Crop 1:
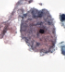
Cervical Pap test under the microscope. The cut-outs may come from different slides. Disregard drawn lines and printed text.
Finding: shift in flora suggestive of bacterial vaginosis
Category: organism
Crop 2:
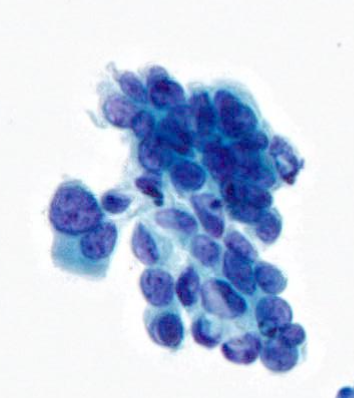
Finding: atypical endocervical cells, favor neoplastic
Category: epithelial cell abnormality, glandular
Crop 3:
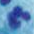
Finding: polymorphonuclear neutrophil(s)
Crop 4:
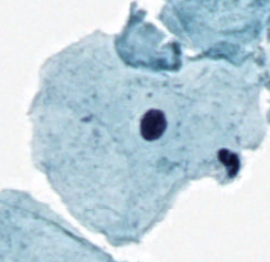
Finding: intermediate squamous cell(s)
Category: normal cellular component
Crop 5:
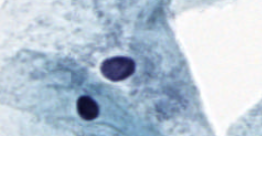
Finding: intermediate squamous cell(s)
Category: normal cellular component
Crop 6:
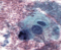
Finding: squamous metaplasia
Category: non-neoplastic finding
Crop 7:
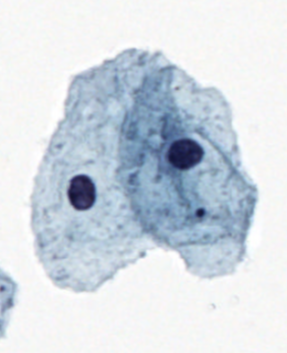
Finding: intermediate squamous cell(s)
Category: normal cellular component
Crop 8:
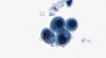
Finding: squamous metaplasia
Category: non-neoplastic finding